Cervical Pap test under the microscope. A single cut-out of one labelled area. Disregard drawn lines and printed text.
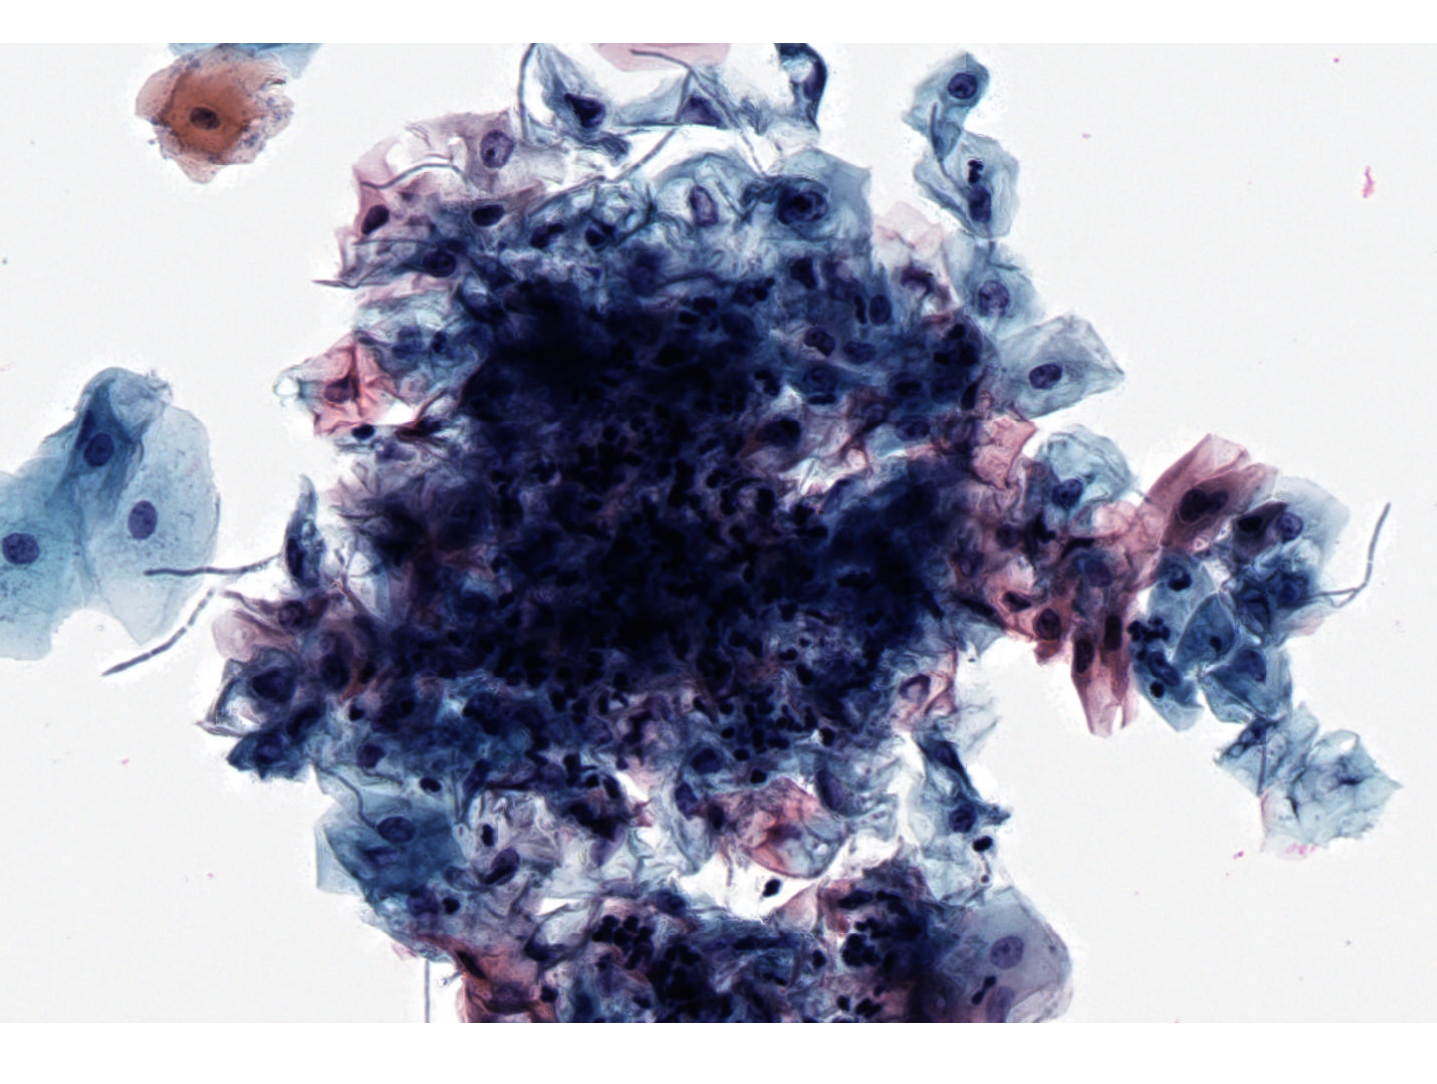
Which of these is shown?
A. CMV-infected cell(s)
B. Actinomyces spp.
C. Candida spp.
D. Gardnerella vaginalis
C. Candida spp.